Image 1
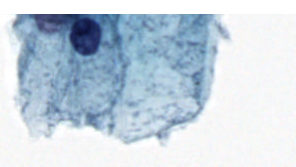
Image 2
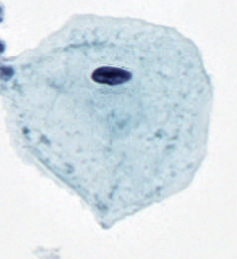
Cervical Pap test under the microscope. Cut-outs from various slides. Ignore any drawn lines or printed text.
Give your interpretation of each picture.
Image 1: intermediate squamous cell(s)
Image 2: superficial squamous cell(s)